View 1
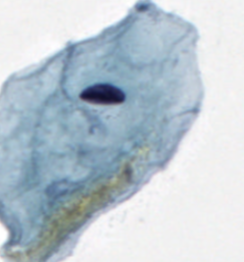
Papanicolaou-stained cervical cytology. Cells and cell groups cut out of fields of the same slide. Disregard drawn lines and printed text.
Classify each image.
Superficial squamous cell(s). Category: normal cellular component.
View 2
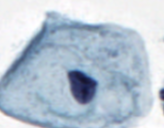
Superficial squamous cell(s).